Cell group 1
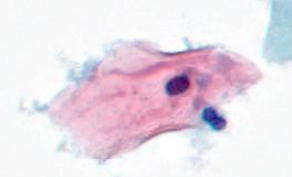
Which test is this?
Gynecologic cytology (Pap test).
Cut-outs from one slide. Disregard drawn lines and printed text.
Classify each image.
Seen here: superficial squamous cell(s) (category: normal cellular component).
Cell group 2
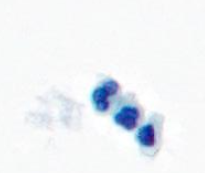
Interpretation: neutrophil(s).
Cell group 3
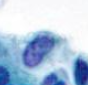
The finding here is histiocyte(s).
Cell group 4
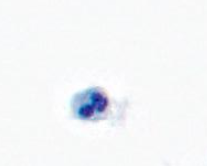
This shows neutrophil(s).
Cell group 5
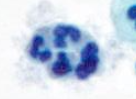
This shows neutrophil(s).